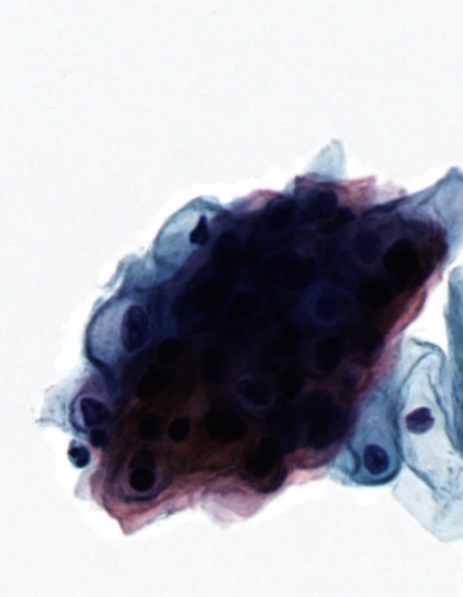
Papanicolaou-stained cervical cytology.
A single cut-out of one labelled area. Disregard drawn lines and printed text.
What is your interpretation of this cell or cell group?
Interpretation: atypical squamous cells of undetermined significance (ASC-US).